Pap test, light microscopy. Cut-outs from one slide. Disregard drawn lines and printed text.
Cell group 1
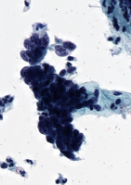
Seen here: adenocarcinoma, not otherwise specified (category: epithelial cell abnormality, glandular).
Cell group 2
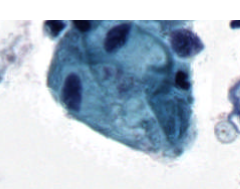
Read as intermediate squamous cell(s).
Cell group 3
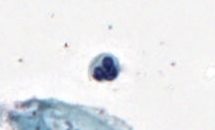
Interpretation: neutrophil(s).